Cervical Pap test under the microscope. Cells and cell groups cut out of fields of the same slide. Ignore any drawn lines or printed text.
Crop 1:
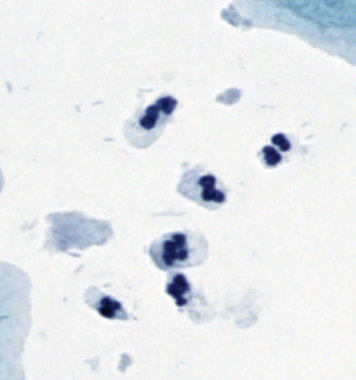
{"finding": "neutrophil(s)"}
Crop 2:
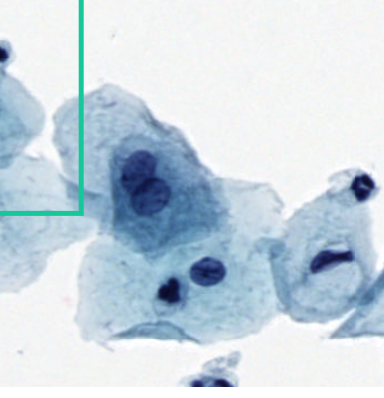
{"finding": "intermediate squamous cell(s)", "category": "normal cellular component"}
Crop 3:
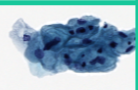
{"finding": "intermediate squamous cell(s)", "category": "normal cellular component"}